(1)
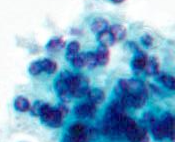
Cervical Pap test under the microscope.
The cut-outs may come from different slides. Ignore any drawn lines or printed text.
Finding: neutrophil(s)
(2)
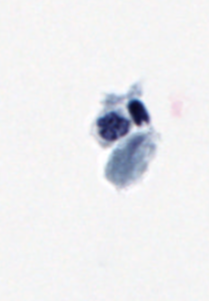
Finding: Trichomonas vaginalis
Category: organism
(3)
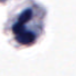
Finding: neutrophil(s)
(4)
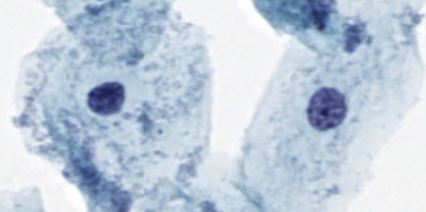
Finding: intermediate squamous cell(s)
Category: normal cellular component
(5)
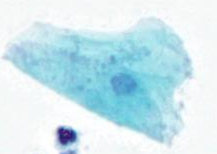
Finding: intermediate squamous cell(s)
Category: normal cellular component
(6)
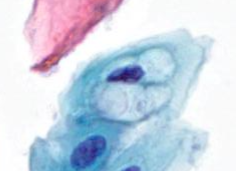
Finding: LSIL
Category: epithelial cell abnormality, squamous
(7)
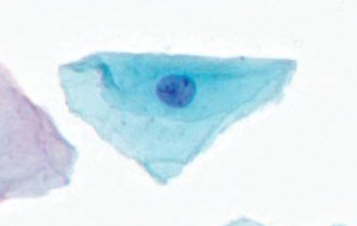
Finding: intermediate squamous cell(s)
Category: normal cellular component
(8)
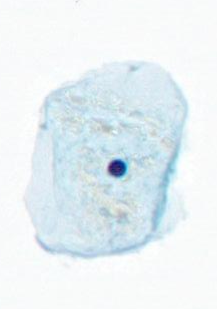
Finding: superficial squamous cell(s)
Category: normal cellular component